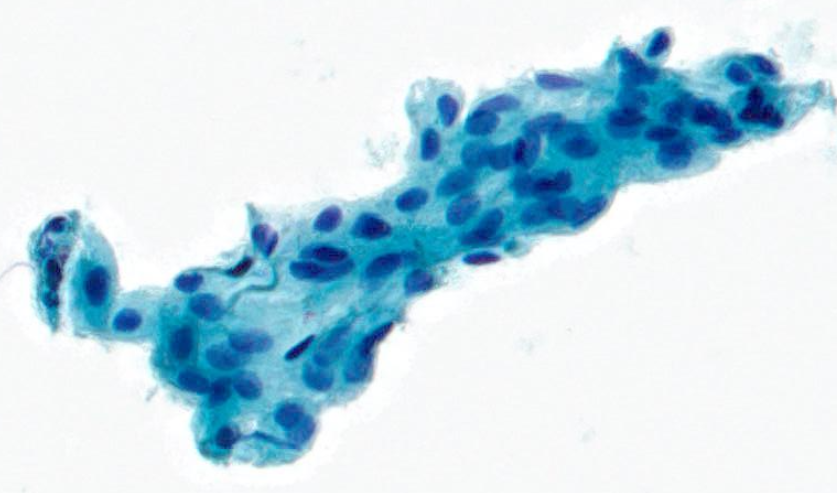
Pap test, light microscopy.
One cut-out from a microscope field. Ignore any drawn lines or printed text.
Finding: squamous metaplasia
Category: non-neoplastic finding